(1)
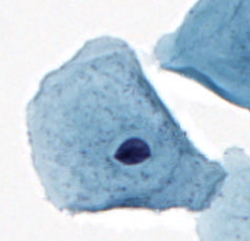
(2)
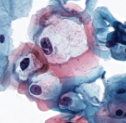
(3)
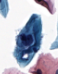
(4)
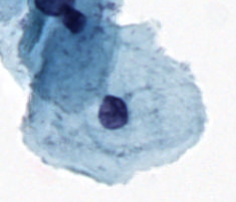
Cervical Pap test under the microscope.
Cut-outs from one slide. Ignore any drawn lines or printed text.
Image 1: intermediate squamous cell(s)
Image 2: LSIL
Image 3: LSIL
Image 4: intermediate squamous cell(s)